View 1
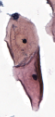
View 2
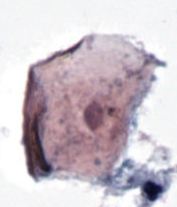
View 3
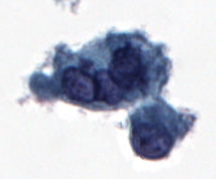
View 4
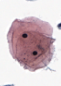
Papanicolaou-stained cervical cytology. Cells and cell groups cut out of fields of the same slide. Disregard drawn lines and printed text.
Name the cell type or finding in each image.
View 1: superficial squamous cell(s)
View 2: superficial squamous cell(s)
View 3: endocervical cells with repair
View 4: superficial squamous cell(s)